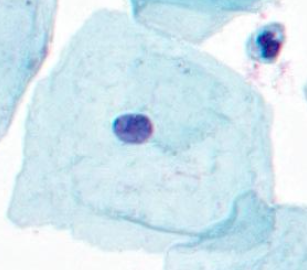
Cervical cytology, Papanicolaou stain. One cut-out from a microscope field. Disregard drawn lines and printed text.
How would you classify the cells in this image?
Intermediate squamous cell(s). Category: normal cellular component.